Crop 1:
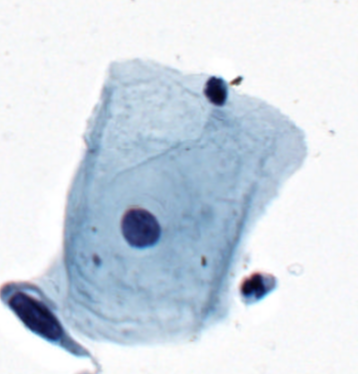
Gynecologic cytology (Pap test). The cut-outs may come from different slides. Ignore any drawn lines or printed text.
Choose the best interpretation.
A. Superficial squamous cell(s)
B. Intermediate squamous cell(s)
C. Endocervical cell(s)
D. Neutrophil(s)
B. Intermediate squamous cell(s)
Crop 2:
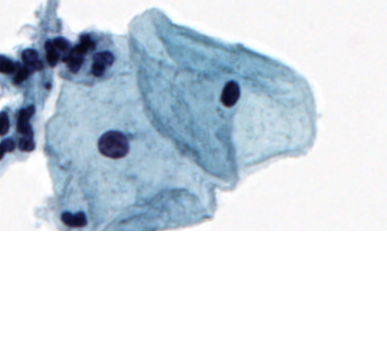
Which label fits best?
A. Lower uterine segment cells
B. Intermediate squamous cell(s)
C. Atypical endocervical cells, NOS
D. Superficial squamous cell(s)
B. Intermediate squamous cell(s)
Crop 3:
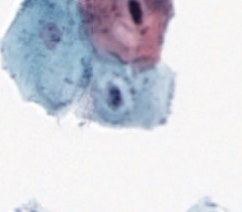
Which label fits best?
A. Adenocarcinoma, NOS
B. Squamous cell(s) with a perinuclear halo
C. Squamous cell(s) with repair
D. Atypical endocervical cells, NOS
B. Squamous cell(s) with a perinuclear halo